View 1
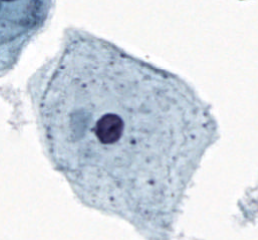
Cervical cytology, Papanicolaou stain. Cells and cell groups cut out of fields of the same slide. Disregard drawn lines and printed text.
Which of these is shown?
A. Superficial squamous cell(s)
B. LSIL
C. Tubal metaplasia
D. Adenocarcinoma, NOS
A. Superficial squamous cell(s)
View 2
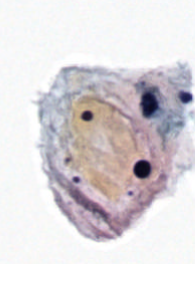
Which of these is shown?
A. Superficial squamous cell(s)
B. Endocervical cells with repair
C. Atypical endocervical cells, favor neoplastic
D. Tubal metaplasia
A. Superficial squamous cell(s)
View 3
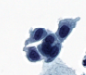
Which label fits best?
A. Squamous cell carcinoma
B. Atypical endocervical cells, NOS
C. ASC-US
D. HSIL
D. HSIL